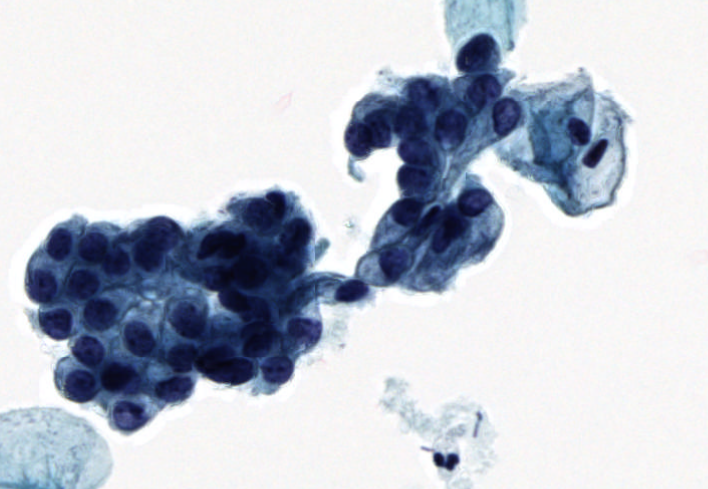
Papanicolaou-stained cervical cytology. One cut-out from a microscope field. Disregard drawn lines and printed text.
Endocervical glandular cell(s). Category: normal cellular component.